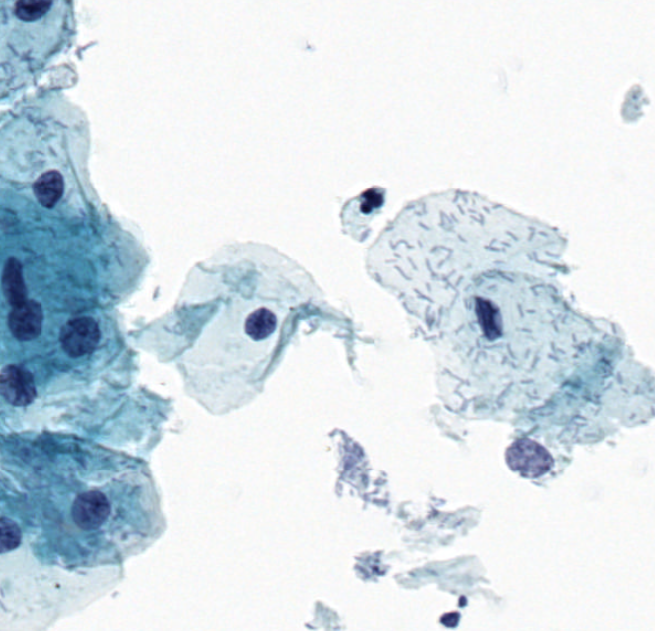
Gynecologic cytology (Pap test).
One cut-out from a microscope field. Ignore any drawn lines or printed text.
{"finding": "intermediate squamous cell(s)", "category": "normal cellular component"}